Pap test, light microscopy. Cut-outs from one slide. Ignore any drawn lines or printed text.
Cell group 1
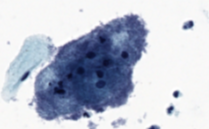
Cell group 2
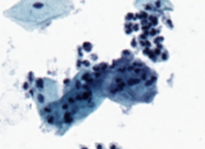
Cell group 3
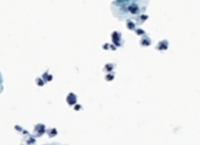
Cell group 1: Gardnerella vaginalis (shift in flora suggestive of bacterial vaginosis)
Cell group 2: polymorphonuclear neutrophil(s)
Cell group 3: polymorphonuclear neutrophil(s)